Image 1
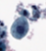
Papanicolaou-stained cervical cytology.
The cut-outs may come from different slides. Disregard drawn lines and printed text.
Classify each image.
This shows parabasal cell(s).
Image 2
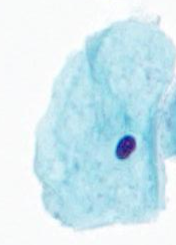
The finding here is superficial squamous cell(s).
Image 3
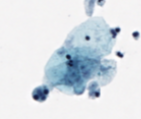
This shows superficial squamous cell(s).
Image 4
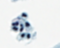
This shows polymorphonuclear neutrophil(s).
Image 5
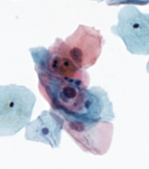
Low-grade squamous intraepithelial lesion (LSIL). Category: epithelial cell abnormality, squamous.
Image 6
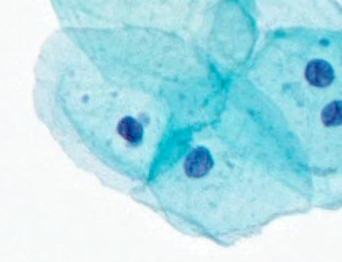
The finding here is intermediate squamous cell(s).
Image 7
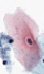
The finding here is squamous cell(s) with repair.
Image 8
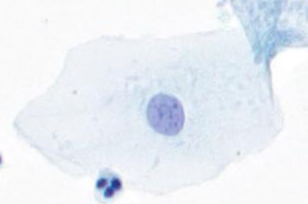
Intermediate squamous cell(s).